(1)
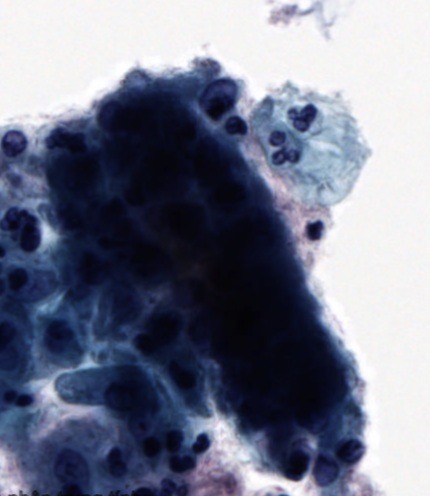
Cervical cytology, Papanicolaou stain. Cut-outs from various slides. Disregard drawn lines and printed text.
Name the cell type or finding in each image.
The finding here is endocervical glandular cell(s).
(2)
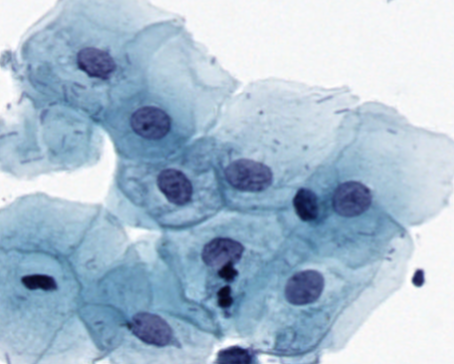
Intermediate squamous cell(s).
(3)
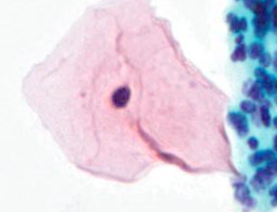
This shows superficial squamous cell(s).
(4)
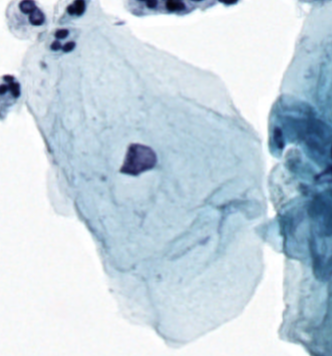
Seen here: intermediate squamous cell(s) (category: normal cellular component).
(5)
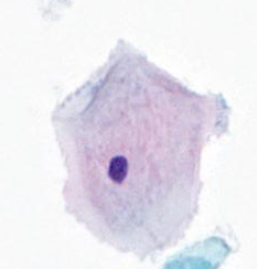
Interpretation: superficial squamous cell(s).
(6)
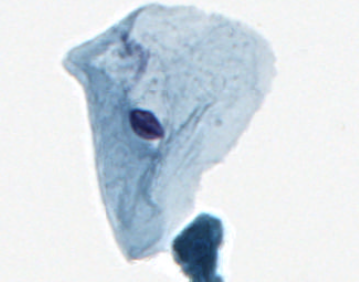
Read as intermediate squamous cell(s).